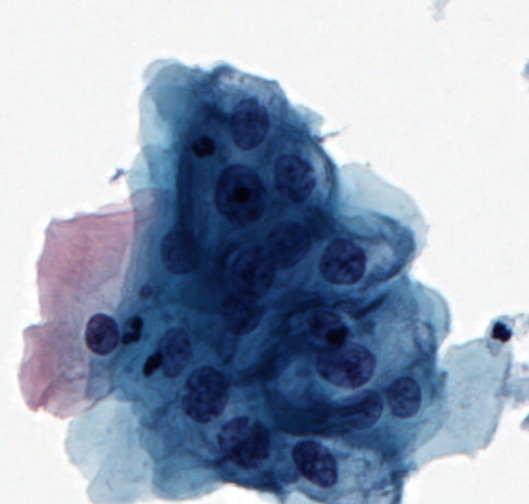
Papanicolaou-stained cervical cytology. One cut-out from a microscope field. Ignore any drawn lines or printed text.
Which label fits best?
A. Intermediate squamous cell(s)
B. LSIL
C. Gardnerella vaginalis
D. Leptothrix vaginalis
B. LSIL